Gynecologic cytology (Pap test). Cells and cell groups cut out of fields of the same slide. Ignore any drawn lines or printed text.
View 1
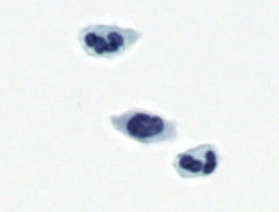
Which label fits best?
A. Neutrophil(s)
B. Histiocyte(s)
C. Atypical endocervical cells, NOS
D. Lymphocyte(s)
A. Neutrophil(s)
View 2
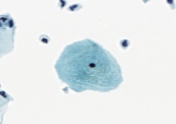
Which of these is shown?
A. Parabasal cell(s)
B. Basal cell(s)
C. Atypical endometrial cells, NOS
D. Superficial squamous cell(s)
D. Superficial squamous cell(s)
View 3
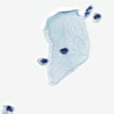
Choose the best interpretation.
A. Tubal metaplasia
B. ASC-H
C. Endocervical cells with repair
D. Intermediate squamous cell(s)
D. Intermediate squamous cell(s)